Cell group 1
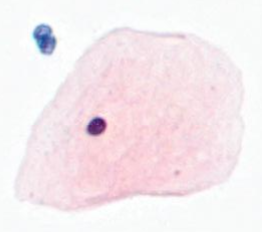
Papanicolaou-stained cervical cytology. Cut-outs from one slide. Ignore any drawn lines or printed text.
The finding here is superficial squamous cell(s).
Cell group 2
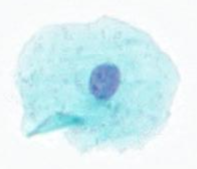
Seen here: intermediate squamous cell(s) (category: normal cellular component).
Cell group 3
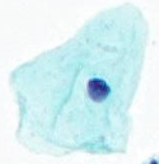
This shows intermediate squamous cell(s).
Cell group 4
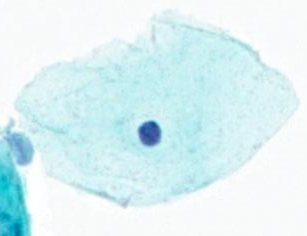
The finding here is superficial squamous cell(s).
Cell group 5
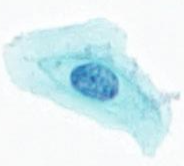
Interpretation: atypical squamous cells of undetermined significance (ASC-US).
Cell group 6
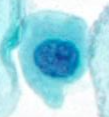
Seen here: parabasal cell(s) (category: normal cellular component).